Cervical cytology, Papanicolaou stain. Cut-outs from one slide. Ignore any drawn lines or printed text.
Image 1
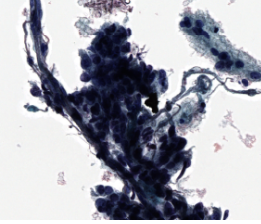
{"finding": "HSIL", "category": "epithelial cell abnormality, squamous"}
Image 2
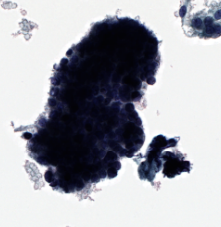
{"finding": "HSIL", "category": "epithelial cell abnormality, squamous"}